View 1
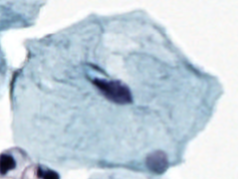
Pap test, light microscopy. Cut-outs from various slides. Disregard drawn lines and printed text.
Read as superficial squamous cell(s).
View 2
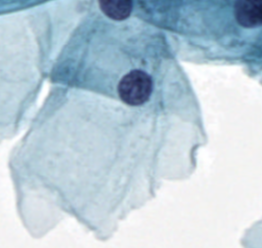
Intermediate squamous cell(s). Category: normal cellular component.
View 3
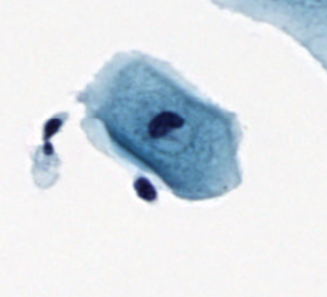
Seen here: superficial squamous cell(s) (category: normal cellular component).